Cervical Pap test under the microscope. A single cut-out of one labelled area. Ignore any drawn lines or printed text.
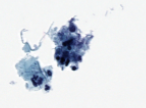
Neutrophil(s).